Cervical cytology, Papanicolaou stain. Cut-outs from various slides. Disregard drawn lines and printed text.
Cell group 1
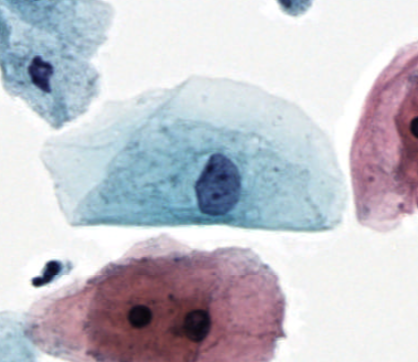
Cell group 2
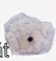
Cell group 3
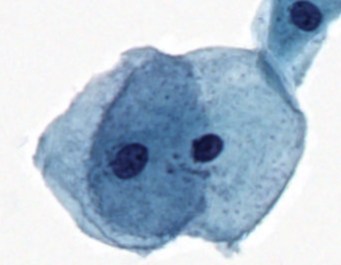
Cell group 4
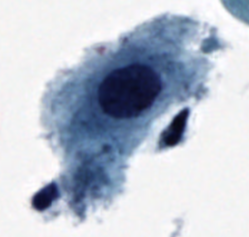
Cell group 1: squamous cell(s) with repair
Cell group 2: superficial squamous cell(s)
Cell group 3: intermediate squamous cell(s)
Cell group 4: Gardnerella vaginalis (shift in flora suggestive of bacterial vaginosis)